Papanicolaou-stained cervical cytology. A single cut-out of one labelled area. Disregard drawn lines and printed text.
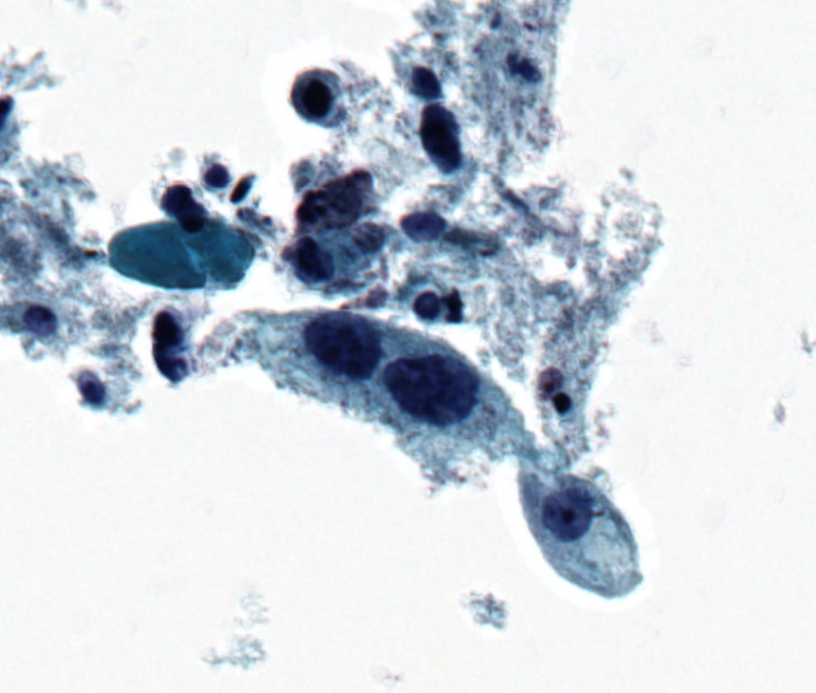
Atypical endocervical cells, not otherwise specified. Category: epithelial cell abnormality, glandular.